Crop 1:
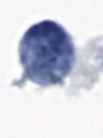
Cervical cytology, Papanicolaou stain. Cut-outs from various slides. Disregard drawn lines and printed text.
This shows HSIL.
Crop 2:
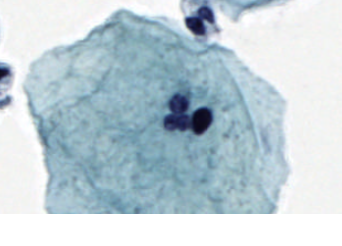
Interpretation: intermediate squamous cell(s).